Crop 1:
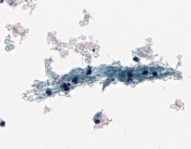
Pap test, light microscopy.
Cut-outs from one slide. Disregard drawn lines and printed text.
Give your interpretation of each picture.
Candida spp.
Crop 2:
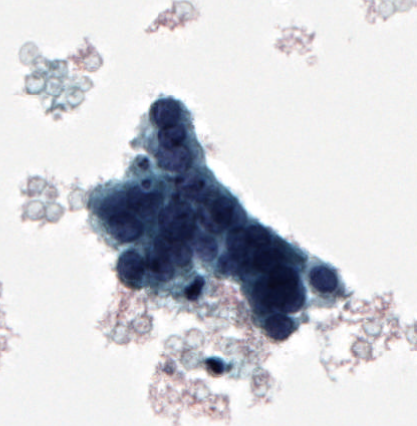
Read as atypical glandular cells, NOS.
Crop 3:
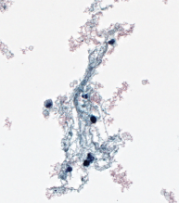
Seen here: Candida spp. (category: organism).
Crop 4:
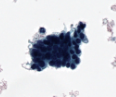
The finding here is atypical glandular cells, NOS.